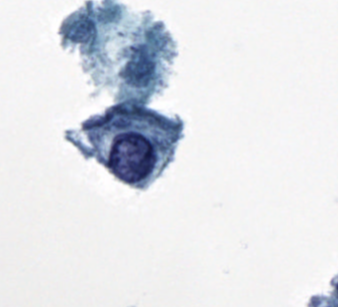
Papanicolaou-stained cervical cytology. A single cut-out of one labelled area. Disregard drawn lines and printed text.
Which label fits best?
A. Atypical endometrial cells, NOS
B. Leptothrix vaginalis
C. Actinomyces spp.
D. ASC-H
D. ASC-H